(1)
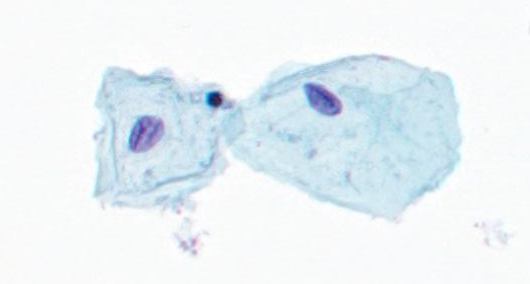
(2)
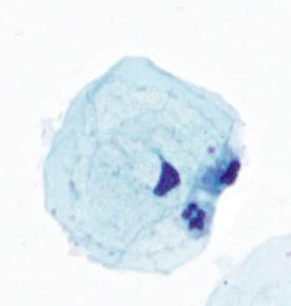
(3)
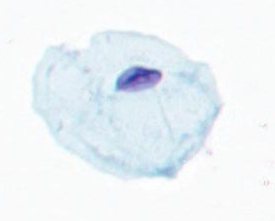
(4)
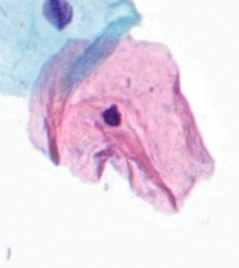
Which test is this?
Papanicolaou-stained cervical cytology.
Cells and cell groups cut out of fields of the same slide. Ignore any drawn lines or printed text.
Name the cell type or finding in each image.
Image 1: intermediate squamous cell(s)
Image 2: intermediate squamous cell(s)
Image 3: intermediate squamous cell(s)
Image 4: superficial squamous cell(s)